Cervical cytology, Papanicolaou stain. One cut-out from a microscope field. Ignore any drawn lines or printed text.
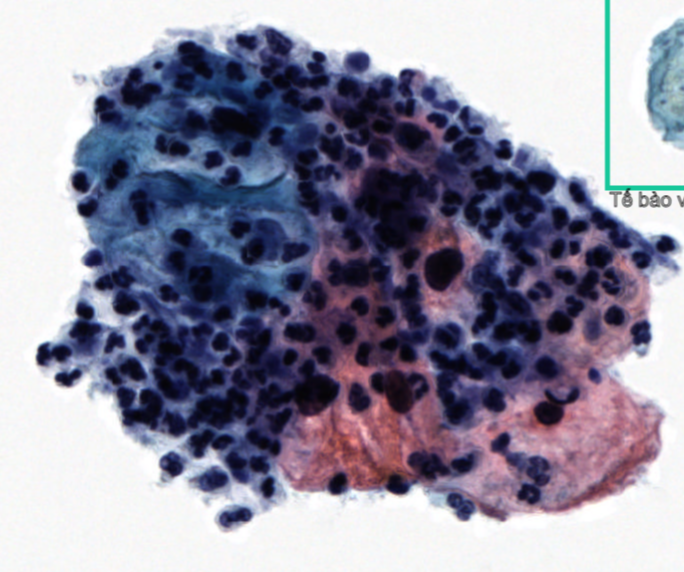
Finding: polymorphonuclear neutrophil(s)